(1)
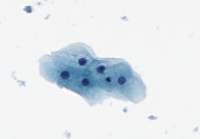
Cervical Pap test under the microscope.
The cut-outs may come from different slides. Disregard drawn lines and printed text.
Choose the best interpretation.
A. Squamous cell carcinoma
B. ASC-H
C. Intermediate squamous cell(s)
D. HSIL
C. Intermediate squamous cell(s)
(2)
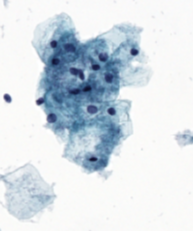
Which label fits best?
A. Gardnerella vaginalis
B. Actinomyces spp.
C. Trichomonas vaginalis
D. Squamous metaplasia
A. Gardnerella vaginalis
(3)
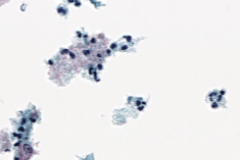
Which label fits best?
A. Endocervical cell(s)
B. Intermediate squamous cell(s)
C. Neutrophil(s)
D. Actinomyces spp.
C. Neutrophil(s)